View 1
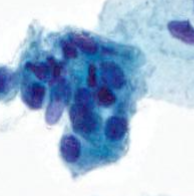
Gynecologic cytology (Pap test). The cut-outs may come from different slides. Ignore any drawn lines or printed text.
Interpretation: endocervical cell(s).
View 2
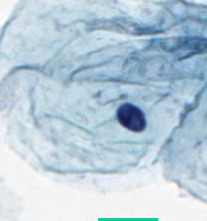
Seen here: intermediate squamous cell(s) (category: normal cellular component).
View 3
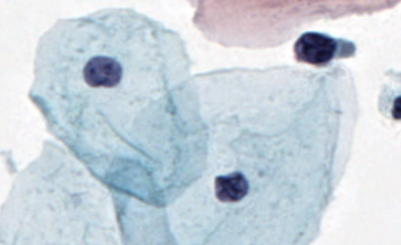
Intermediate squamous cell(s). Category: normal cellular component.
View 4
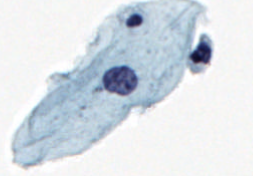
The finding here is intermediate squamous cell(s).
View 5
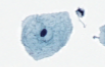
Interpretation: intermediate squamous cell(s).
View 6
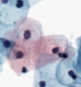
Superficial squamous cell(s). Category: normal cellular component.